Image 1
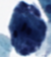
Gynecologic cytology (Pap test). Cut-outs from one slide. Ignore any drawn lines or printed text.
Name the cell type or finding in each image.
This shows Gardnerella vaginalis.
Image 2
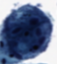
Interpretation: Gardnerella vaginalis.
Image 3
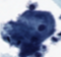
Read as Gardnerella vaginalis.
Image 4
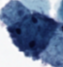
Seen here: Gardnerella vaginalis (category: organism).
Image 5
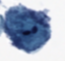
Gardnerella vaginalis. Category: organism.
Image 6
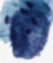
Interpretation: Gardnerella vaginalis.